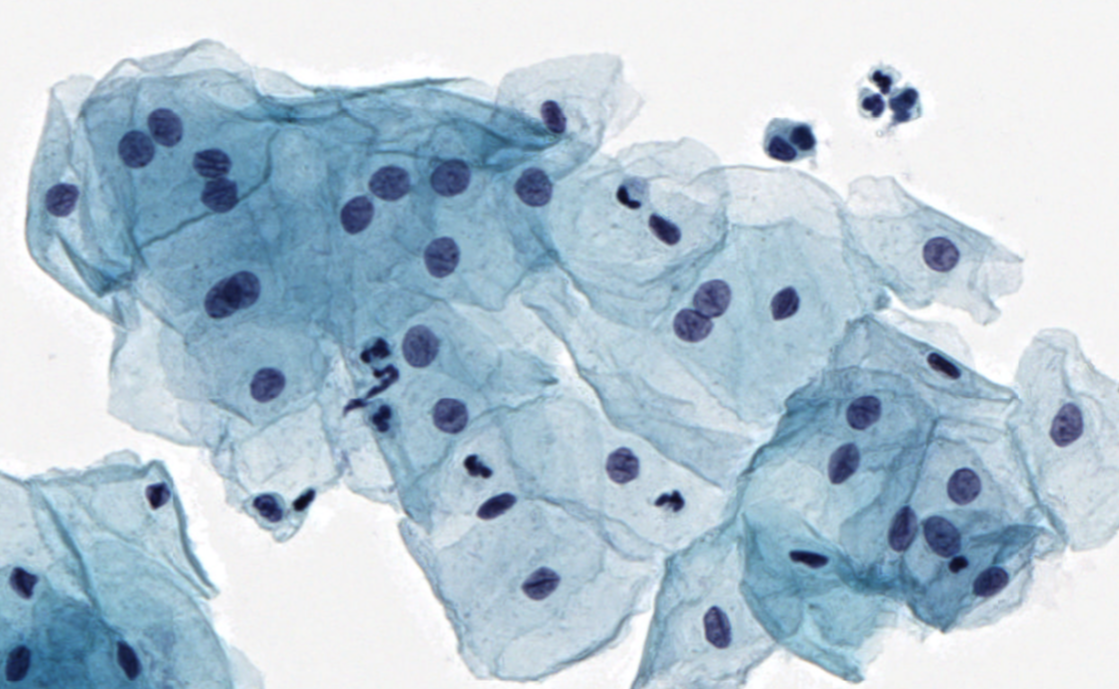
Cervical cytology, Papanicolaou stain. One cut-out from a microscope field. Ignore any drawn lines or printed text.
Intermediate squamous cell(s). Category: normal cellular component.